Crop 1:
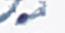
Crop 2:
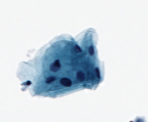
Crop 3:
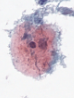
Papanicolaou-stained cervical cytology.
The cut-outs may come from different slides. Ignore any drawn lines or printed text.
Crop 1: endocervical cell(s)
Crop 2: squamous metaplasia
Crop 3: superficial squamous cell(s)